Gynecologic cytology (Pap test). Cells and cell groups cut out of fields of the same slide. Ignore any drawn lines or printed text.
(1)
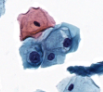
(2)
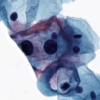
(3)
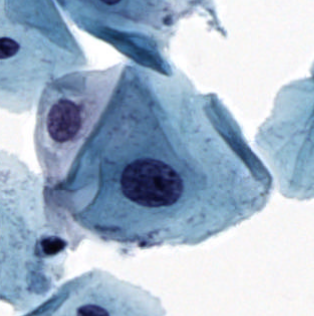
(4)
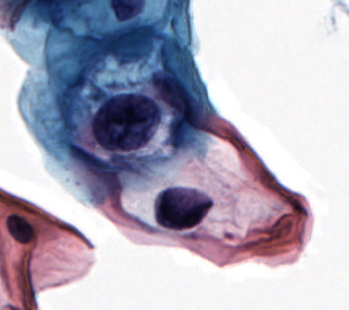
Image 1: low-grade squamous intraepithelial lesion (LSIL)
Image 2: low-grade squamous intraepithelial lesion (LSIL)
Image 3: low-grade squamous intraepithelial lesion (LSIL)
Image 4: low-grade squamous intraepithelial lesion (LSIL)